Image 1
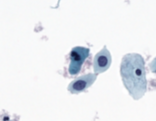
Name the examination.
Pap test, light microscopy.
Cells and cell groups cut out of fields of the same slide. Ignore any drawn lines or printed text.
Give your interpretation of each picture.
The finding here is HSIL.
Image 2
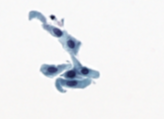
Read as squamous metaplasia.
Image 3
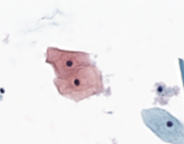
Read as superficial squamous cell(s).
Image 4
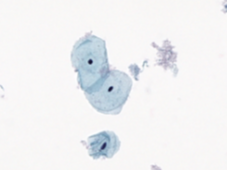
Seen here: superficial squamous cell(s) (category: normal cellular component).
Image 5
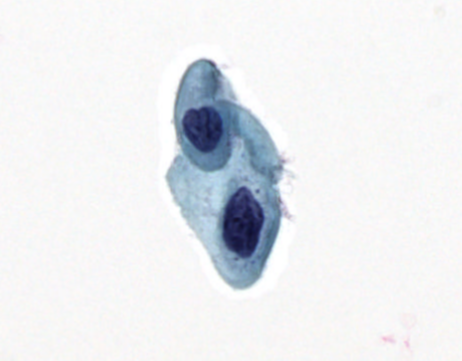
Interpretation: low-grade squamous intraepithelial lesion (LSIL).